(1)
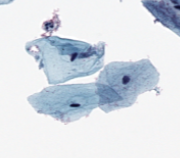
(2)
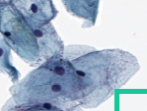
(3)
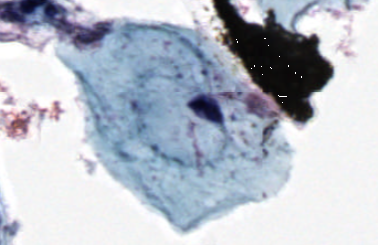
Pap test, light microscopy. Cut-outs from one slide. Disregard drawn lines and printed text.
Image 1: intermediate squamous cell(s)
Image 2: intermediate squamous cell(s)
Image 3: intermediate squamous cell(s)